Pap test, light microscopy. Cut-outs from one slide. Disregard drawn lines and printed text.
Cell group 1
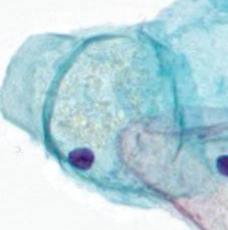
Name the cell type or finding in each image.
Read as superficial squamous cell(s).
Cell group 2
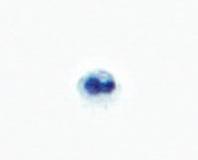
The finding here is polymorphonuclear neutrophil(s).
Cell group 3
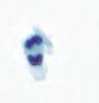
Read as polymorphonuclear neutrophil(s).
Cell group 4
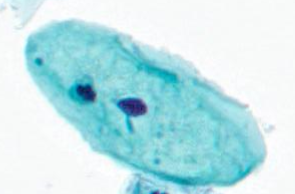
Read as superficial squamous cell(s).
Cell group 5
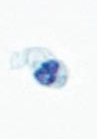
This shows polymorphonuclear neutrophil(s).